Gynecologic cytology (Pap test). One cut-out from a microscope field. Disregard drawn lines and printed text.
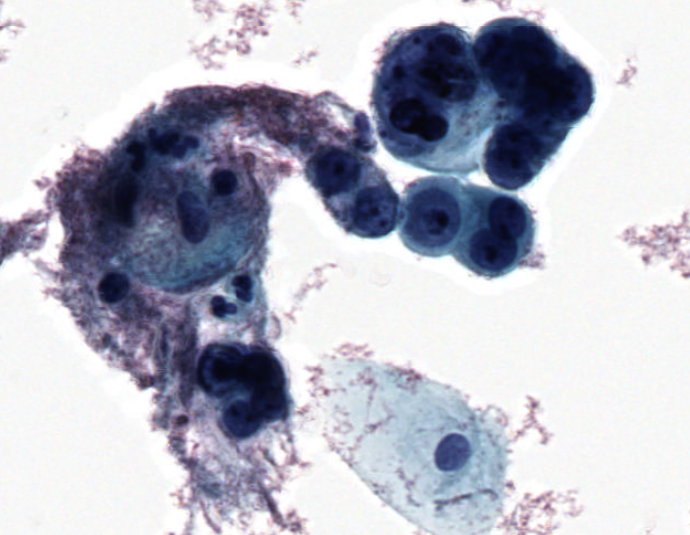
Finding: endocervical adenocarcinoma
Category: epithelial cell abnormality, glandular